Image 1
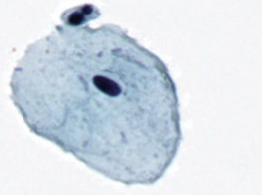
Cervical Pap test under the microscope.
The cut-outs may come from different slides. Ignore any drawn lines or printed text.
The finding here is superficial squamous cell(s).
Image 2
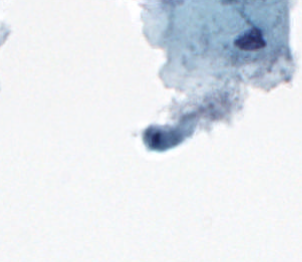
Seen here: Trichomonas vaginalis (category: organism).
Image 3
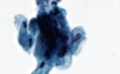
Atypical squamous cells, cannot exclude HSIL (ASC-H). Category: epithelial cell abnormality, squamous.
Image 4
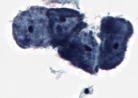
This shows Gardnerella vaginalis.
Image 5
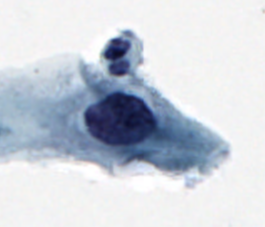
Squamous cell(s) with repair. Category: non-neoplastic finding.
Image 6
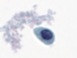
This shows HSIL.
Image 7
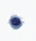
Atypical squamous cells, cannot exclude HSIL (ASC-H). Category: epithelial cell abnormality, squamous.
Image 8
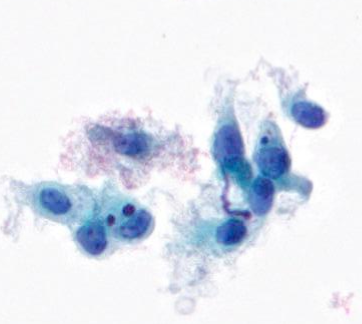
Interpretation: HSIL.